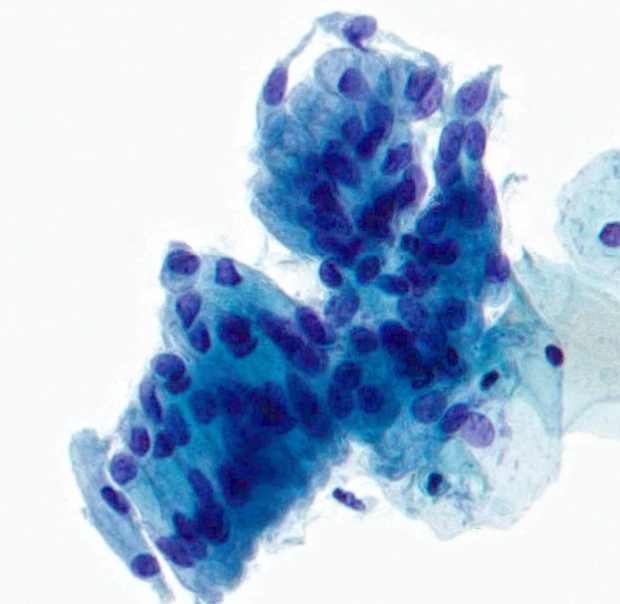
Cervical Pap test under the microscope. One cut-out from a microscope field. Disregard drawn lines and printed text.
Endocervical cell(s). Category: normal cellular component.